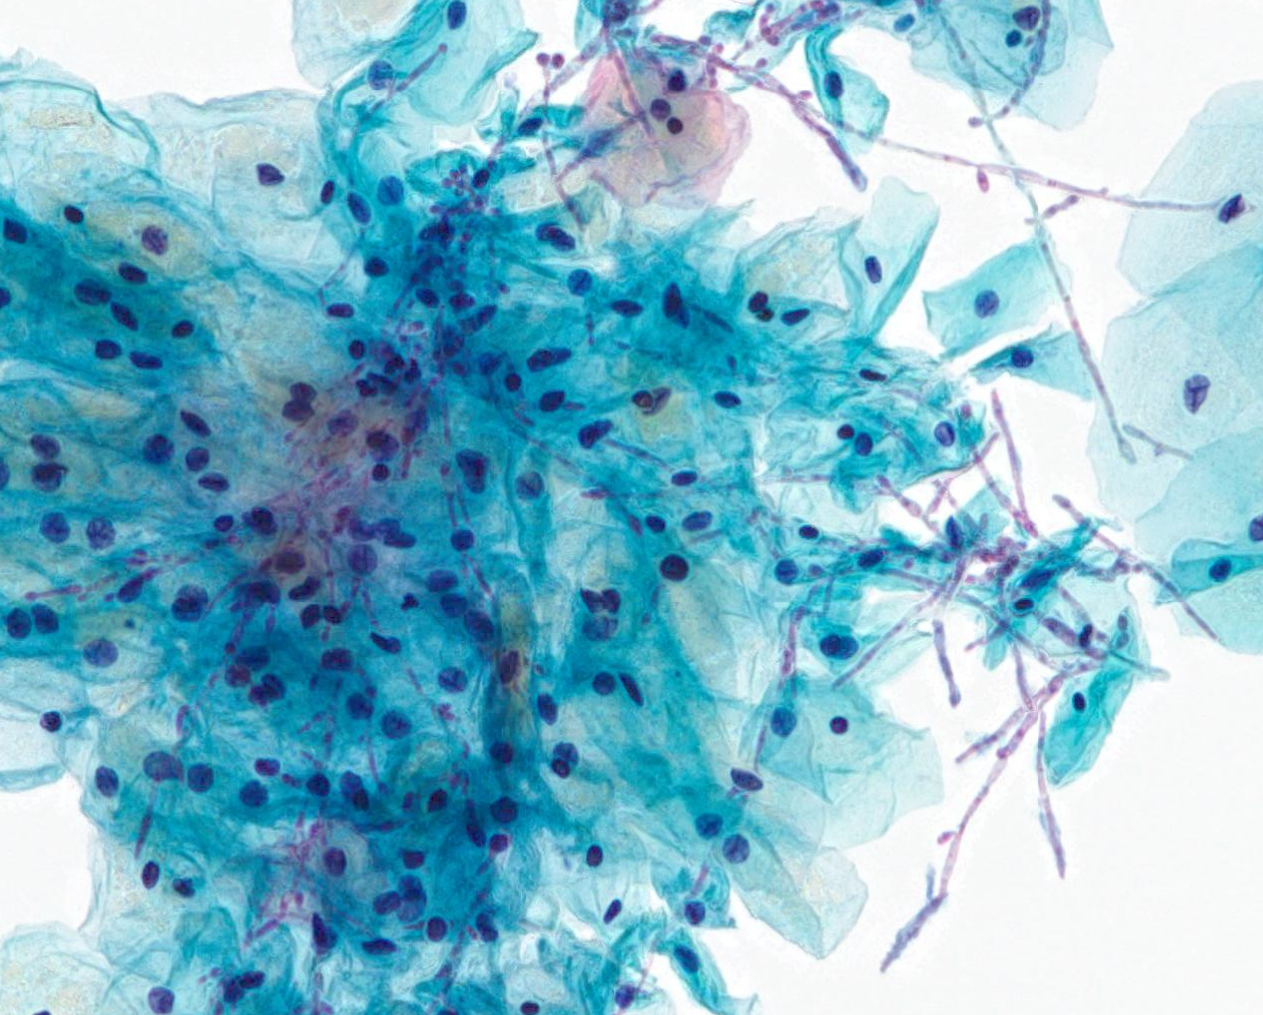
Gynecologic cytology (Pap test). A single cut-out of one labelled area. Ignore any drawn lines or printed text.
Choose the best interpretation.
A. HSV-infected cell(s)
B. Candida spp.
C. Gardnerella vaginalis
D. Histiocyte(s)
B. Candida spp.